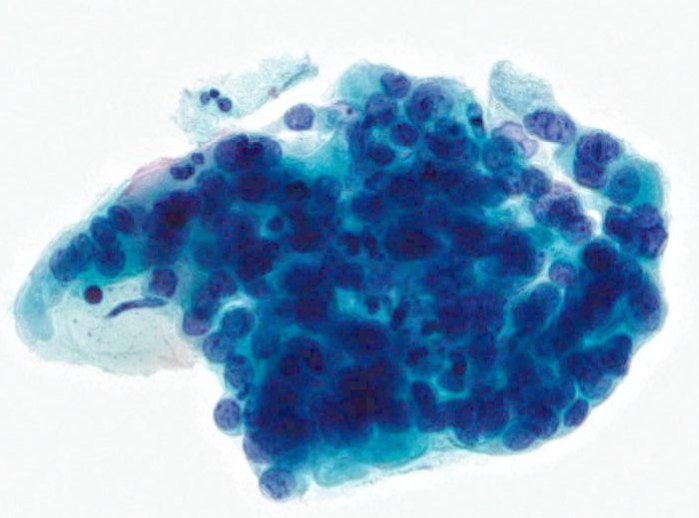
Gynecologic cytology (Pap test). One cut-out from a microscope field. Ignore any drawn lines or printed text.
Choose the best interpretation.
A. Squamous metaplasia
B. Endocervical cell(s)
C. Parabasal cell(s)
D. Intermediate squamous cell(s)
B. Endocervical cell(s)